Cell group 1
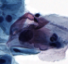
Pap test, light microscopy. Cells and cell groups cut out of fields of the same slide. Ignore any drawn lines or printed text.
This shows low-grade squamous intraepithelial lesion (LSIL).
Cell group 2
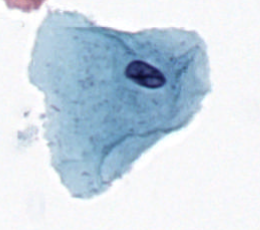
Interpretation: intermediate squamous cell(s).
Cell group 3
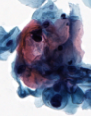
Seen here: low-grade squamous intraepithelial lesion (LSIL) (category: epithelial cell abnormality, squamous).
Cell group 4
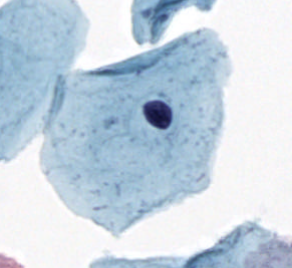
Intermediate squamous cell(s).
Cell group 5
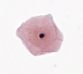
Superficial squamous cell(s). Category: normal cellular component.